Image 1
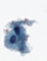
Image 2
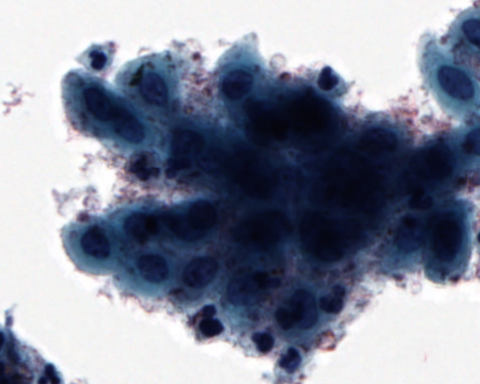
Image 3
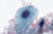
Pap test, light microscopy.
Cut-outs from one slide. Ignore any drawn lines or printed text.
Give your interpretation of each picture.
Image 1: parabasal cell(s)
Image 2: parabasal cell(s)
Image 3: parabasal cell(s)